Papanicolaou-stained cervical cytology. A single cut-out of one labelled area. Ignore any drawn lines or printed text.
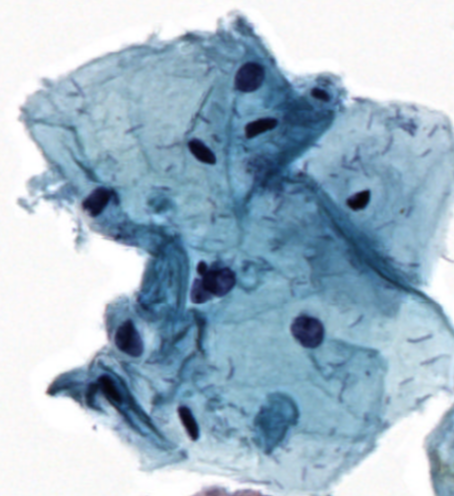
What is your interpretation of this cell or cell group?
Interpretation: intermediate squamous cell(s).